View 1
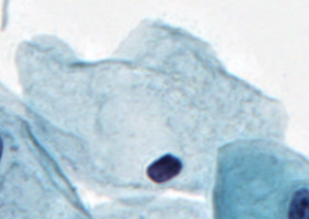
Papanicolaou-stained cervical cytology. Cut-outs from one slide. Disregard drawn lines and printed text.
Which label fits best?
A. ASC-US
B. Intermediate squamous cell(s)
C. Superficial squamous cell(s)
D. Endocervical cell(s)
C. Superficial squamous cell(s)
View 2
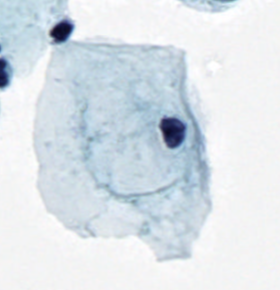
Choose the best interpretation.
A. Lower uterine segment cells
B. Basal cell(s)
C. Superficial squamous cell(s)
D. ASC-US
C. Superficial squamous cell(s)